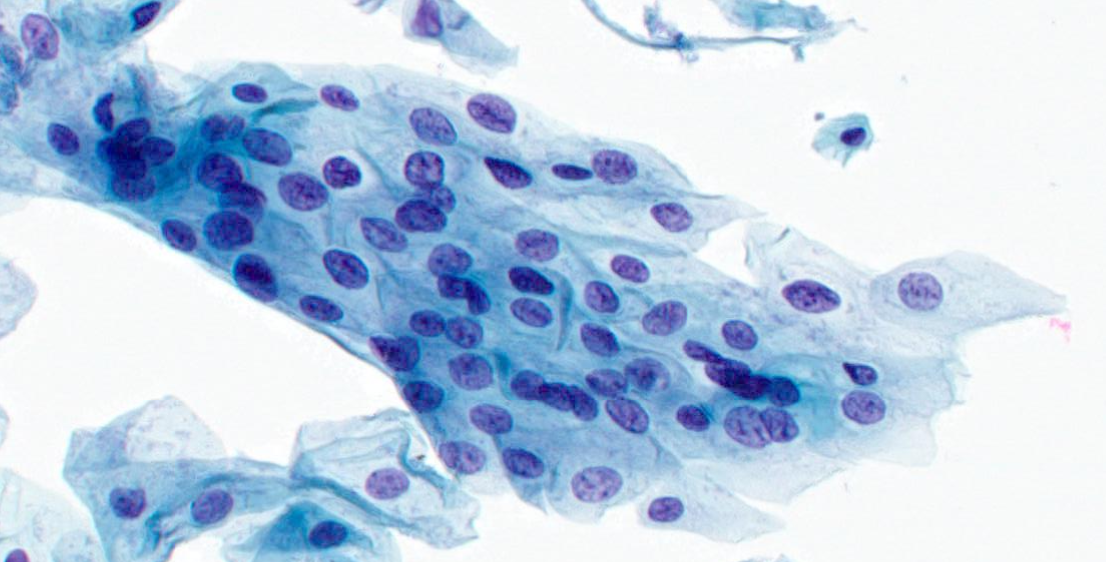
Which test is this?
Papanicolaou-stained cervical cytology.
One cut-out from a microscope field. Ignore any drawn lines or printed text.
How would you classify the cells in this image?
Interpretation: squamous metaplasia.